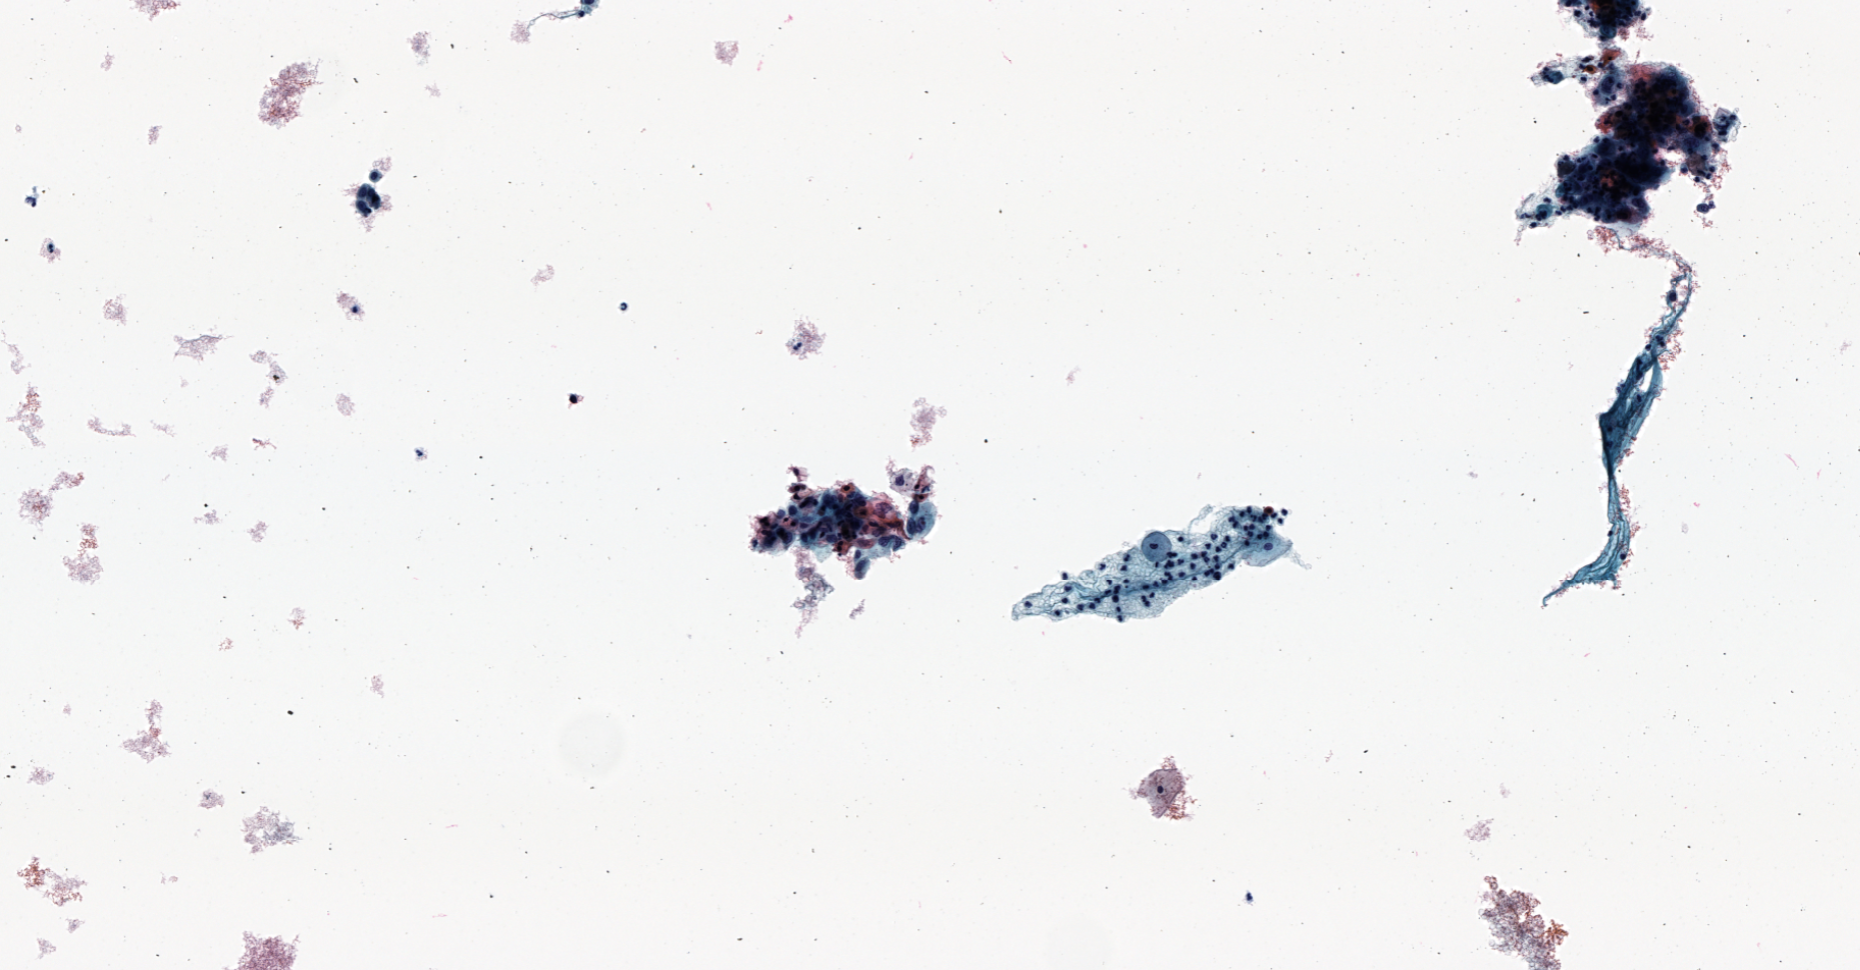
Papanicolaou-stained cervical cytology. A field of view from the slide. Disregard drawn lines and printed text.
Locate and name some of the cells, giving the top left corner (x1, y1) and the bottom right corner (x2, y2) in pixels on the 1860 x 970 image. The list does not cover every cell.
Lymphocyte(s) at x1=537, y1=372, x2=604, y2=427
Squamous metaplasia at x1=1088, y1=475, x2=1226, y2=622